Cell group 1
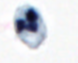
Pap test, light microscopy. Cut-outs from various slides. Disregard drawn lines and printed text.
This shows polymorphonuclear neutrophil(s).
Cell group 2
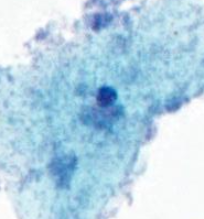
The finding here is Gardnerella vaginalis (shift in flora suggestive of bacterial vaginosis).
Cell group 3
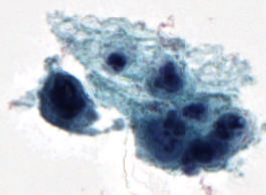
HSIL.
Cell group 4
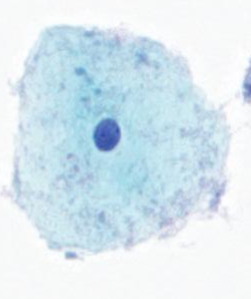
This shows intermediate squamous cell(s).
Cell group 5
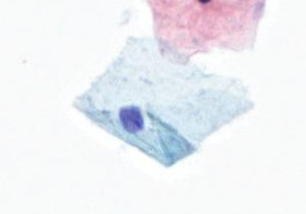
Seen here: intermediate squamous cell(s) (category: normal cellular component).
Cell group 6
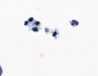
The finding here is polymorphonuclear neutrophil(s).
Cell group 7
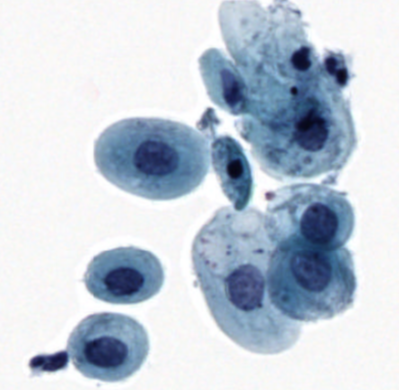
The finding here is squamous cell(s) with repair.
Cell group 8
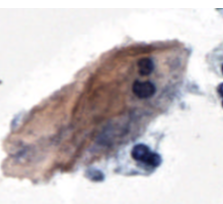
Seen here: superficial squamous cell(s) (category: normal cellular component).